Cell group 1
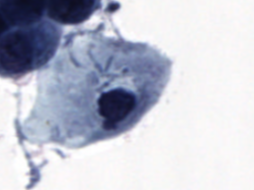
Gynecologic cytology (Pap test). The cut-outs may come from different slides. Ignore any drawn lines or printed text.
Finding: intermediate squamous cell(s)
Category: normal cellular component
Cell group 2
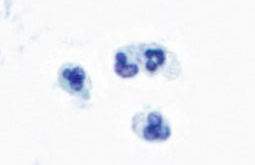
Finding: neutrophil(s)
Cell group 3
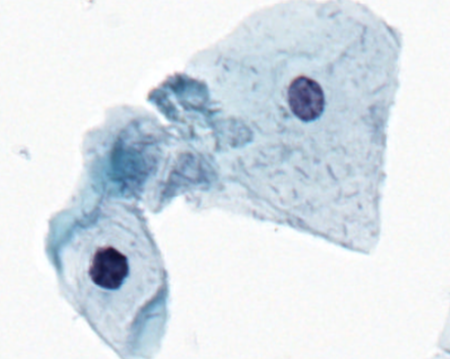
Finding: intermediate squamous cell(s)
Category: normal cellular component
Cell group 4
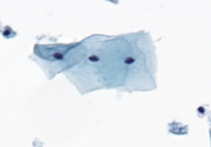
Finding: superficial squamous cell(s)
Category: normal cellular component
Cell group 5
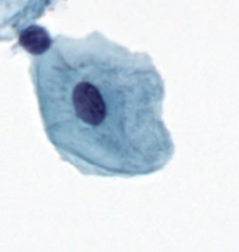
Finding: parabasal cell(s)
Category: normal cellular component